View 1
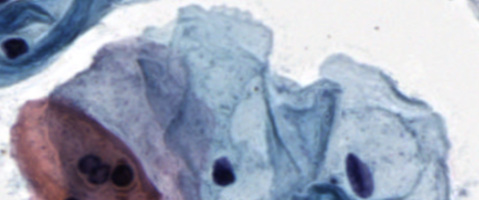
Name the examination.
Papanicolaou-stained cervical cytology.
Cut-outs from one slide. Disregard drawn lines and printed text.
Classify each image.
Superficial squamous cell(s).
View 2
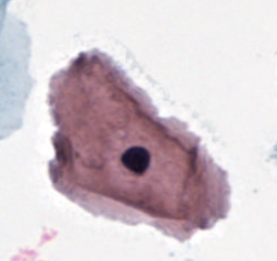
Superficial squamous cell(s). Category: normal cellular component.
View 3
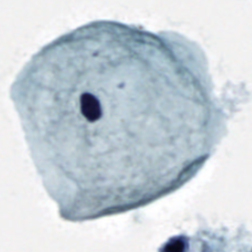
The finding here is superficial squamous cell(s).
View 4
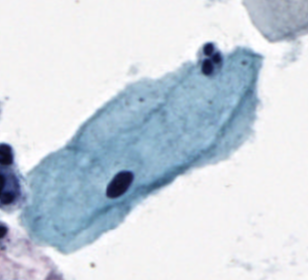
This shows superficial squamous cell(s).
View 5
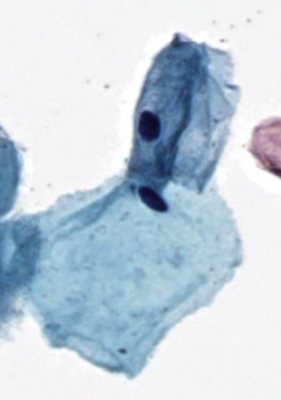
Superficial squamous cell(s). Category: normal cellular component.